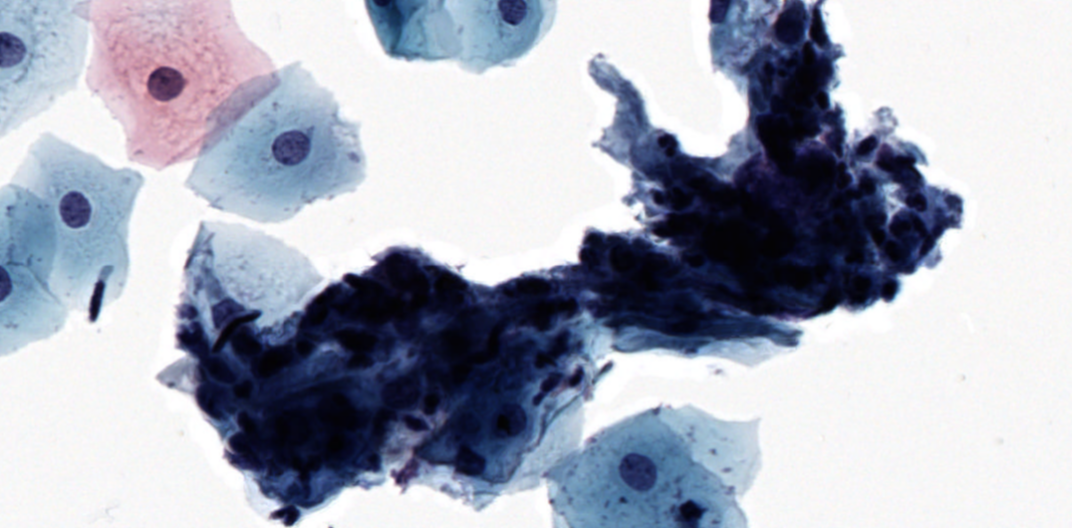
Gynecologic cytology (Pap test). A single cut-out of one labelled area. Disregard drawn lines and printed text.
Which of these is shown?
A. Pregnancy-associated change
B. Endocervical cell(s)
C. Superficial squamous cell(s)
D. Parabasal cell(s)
B. Endocervical cell(s)